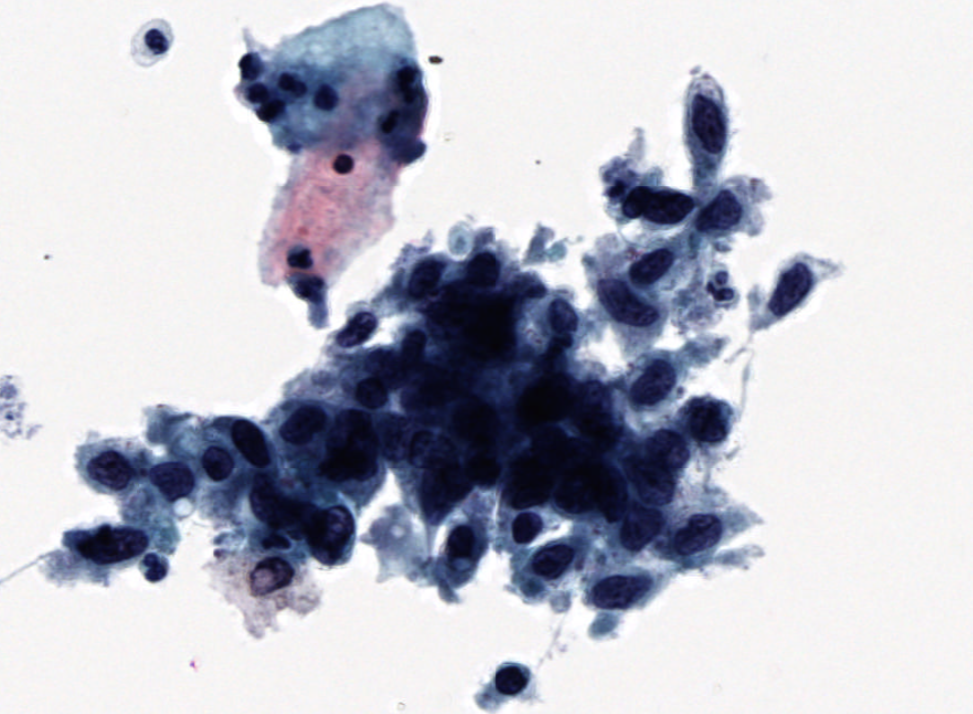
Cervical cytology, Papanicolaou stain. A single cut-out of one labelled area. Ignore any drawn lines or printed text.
Seen here: high-grade squamous intraepithelial lesion (HSIL) (category: epithelial cell abnormality, squamous).